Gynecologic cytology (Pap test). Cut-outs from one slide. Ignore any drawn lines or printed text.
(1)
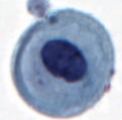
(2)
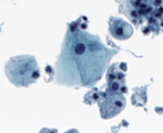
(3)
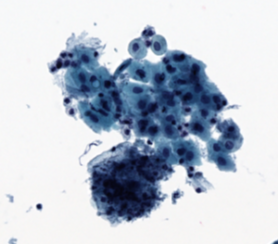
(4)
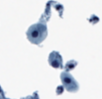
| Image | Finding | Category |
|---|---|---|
| 1 | squamous metaplasia | non-neoplastic finding |
| 2 | intermediate squamous cell(s) | normal cellular component |
| 3 | squamous metaplasia | non-neoplastic finding |
| 4 | squamous metaplasia | non-neoplastic finding |